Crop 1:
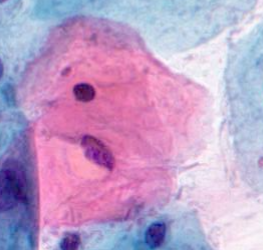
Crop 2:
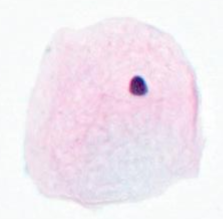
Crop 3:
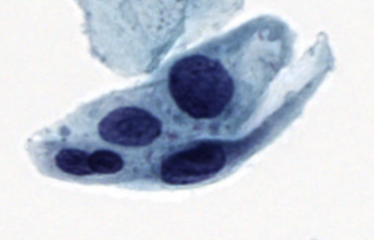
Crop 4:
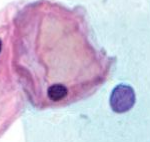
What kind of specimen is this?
Papanicolaou-stained cervical cytology.
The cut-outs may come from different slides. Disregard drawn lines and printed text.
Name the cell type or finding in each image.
Crop 1: superficial squamous cell(s)
Crop 2: superficial squamous cell(s)
Crop 3: atypical squamous cells, cannot exclude HSIL (ASC-H)
Crop 4: superficial squamous cell(s)